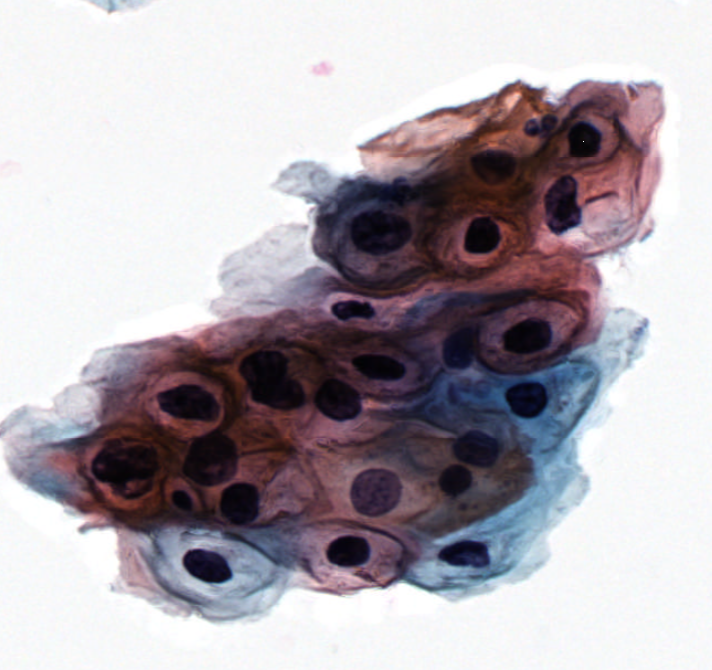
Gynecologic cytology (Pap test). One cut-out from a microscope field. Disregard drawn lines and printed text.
Finding: low-grade squamous intraepithelial lesion (LSIL)
Category: epithelial cell abnormality, squamous